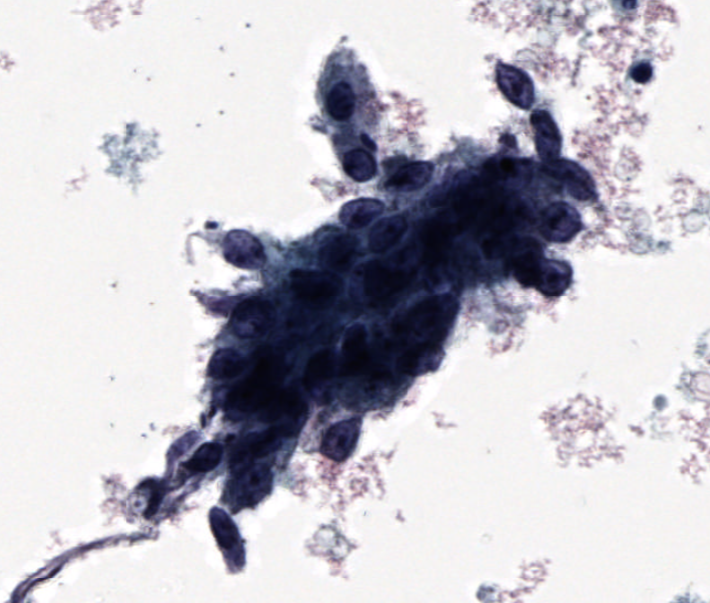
Pap test, light microscopy.
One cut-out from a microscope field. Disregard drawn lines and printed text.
Seen here: adenocarcinoma, NOS (category: epithelial cell abnormality, glandular).